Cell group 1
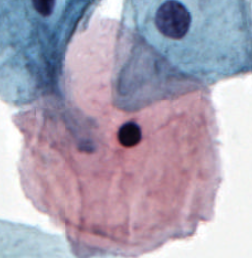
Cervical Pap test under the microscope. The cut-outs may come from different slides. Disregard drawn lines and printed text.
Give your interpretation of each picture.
Seen here: superficial squamous cell(s) (category: normal cellular component).
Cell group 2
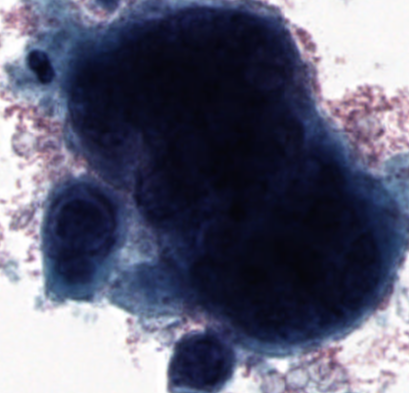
Seen here: HSV-infected cell(s) (category: organism).
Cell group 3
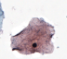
The finding here is superficial squamous cell(s).
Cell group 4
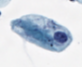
This shows atypical squamous cells of undetermined significance (ASC-US).
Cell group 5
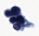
Atypical squamous cells, cannot exclude HSIL (ASC-H).
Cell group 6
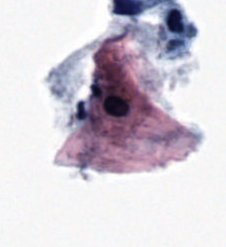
Seen here: superficial squamous cell(s) (category: normal cellular component).